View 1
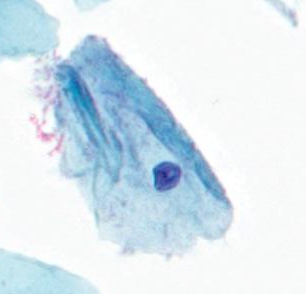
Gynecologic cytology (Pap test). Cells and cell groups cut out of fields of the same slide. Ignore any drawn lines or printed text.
Seen here: intermediate squamous cell(s) (category: normal cellular component).
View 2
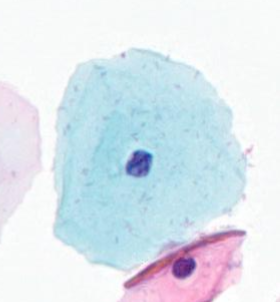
Read as superficial squamous cell(s).
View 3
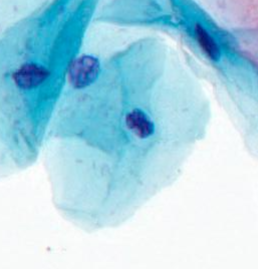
Intermediate squamous cell(s).
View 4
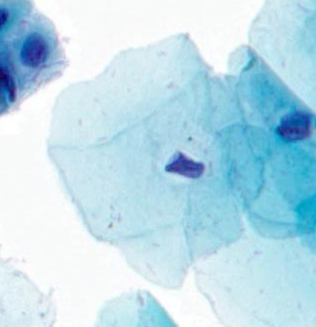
This shows intermediate squamous cell(s).